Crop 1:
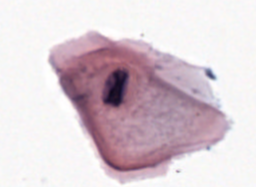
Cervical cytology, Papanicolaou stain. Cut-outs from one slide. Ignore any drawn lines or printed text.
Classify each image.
Superficial squamous cell(s). Category: normal cellular component.
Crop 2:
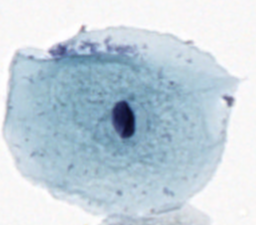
This shows superficial squamous cell(s).
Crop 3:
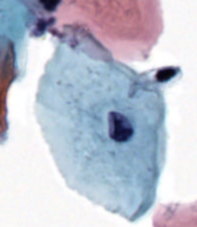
Superficial squamous cell(s).
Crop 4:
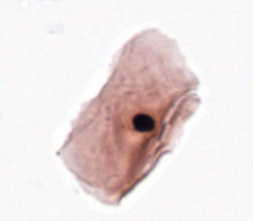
Seen here: superficial squamous cell(s) (category: normal cellular component).